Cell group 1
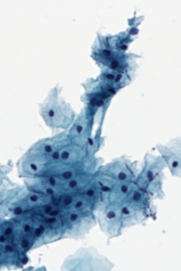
Gynecologic cytology (Pap test).
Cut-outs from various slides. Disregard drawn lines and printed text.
The finding here is Candida spp.
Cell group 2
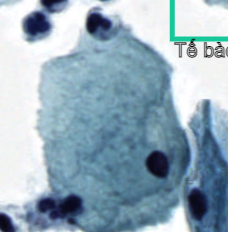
Intermediate squamous cell(s).
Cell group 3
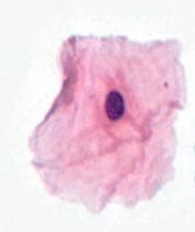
This shows superficial squamous cell(s).
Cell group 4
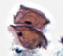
Superficial squamous cell(s). Category: normal cellular component.
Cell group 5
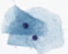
Intermediate squamous cell(s).